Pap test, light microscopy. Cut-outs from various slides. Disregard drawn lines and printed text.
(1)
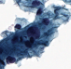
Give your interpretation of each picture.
Intermediate squamous cell(s).
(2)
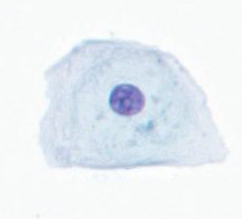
The finding here is intermediate squamous cell(s).
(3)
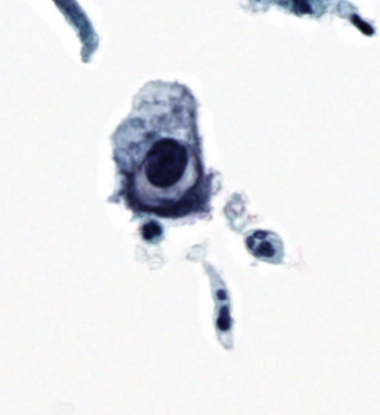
LSIL.
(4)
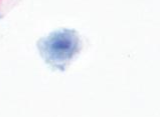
Interpretation: Trichomonas vaginalis.
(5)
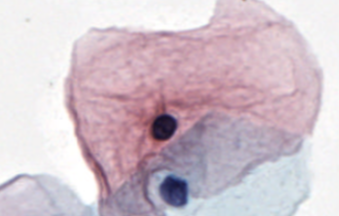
The finding here is superficial squamous cell(s).
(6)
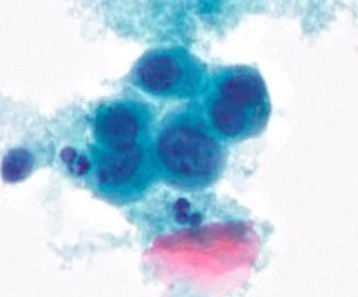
Read as endocervical adenocarcinoma.
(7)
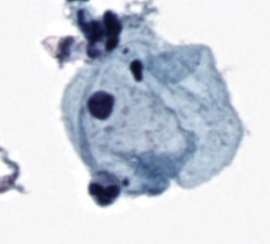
This shows intermediate squamous cell(s).
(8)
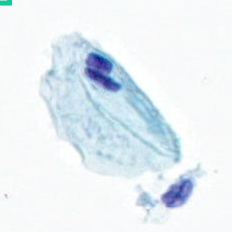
Superficial squamous cell(s).